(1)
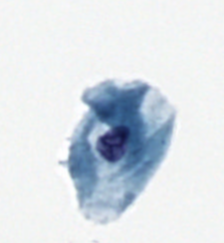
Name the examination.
Gynecologic cytology (Pap test).
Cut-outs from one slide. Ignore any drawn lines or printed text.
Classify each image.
This shows squamous cell(s) with repair.
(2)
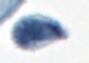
Interpretation: Trichomonas vaginalis.
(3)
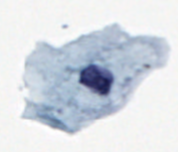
This shows intermediate squamous cell(s).